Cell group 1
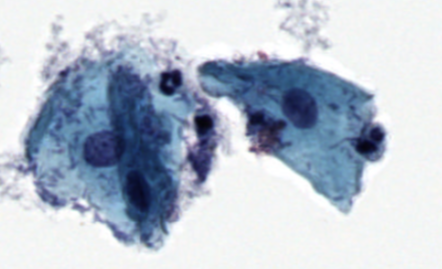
Gynecologic cytology (Pap test).
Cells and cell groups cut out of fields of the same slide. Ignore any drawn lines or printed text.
Intermediate squamous cell(s). Category: normal cellular component.
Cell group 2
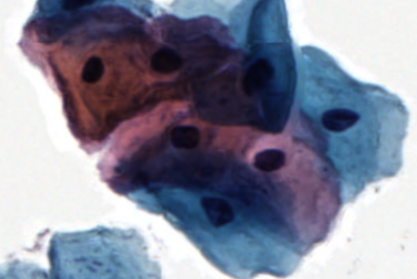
Superficial squamous cell(s). Category: normal cellular component.
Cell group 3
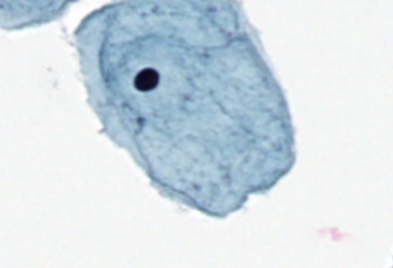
The finding here is superficial squamous cell(s).
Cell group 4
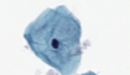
This shows superficial squamous cell(s).
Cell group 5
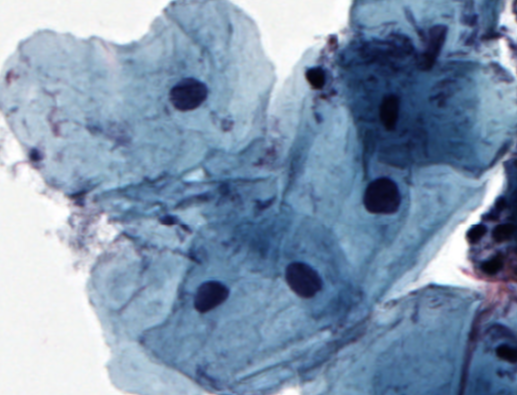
The finding here is superficial squamous cell(s).
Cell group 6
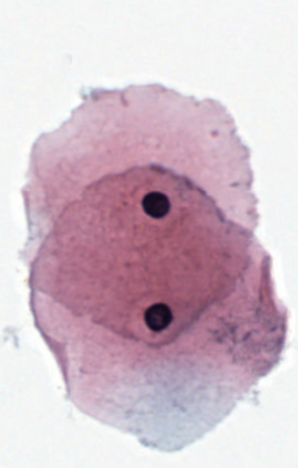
Superficial squamous cell(s).
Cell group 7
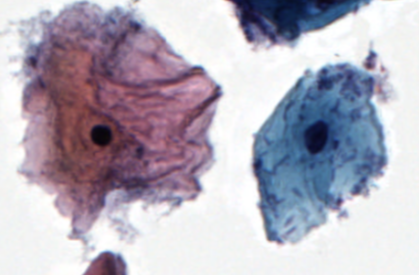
This shows superficial squamous cell(s).
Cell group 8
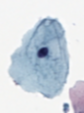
Read as intermediate squamous cell(s).